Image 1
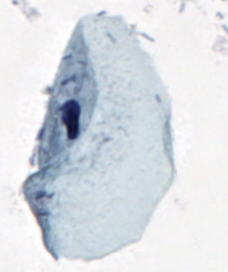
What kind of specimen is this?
Cervical cytology, Papanicolaou stain.
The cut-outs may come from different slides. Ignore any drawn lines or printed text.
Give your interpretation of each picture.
Read as intermediate squamous cell(s).
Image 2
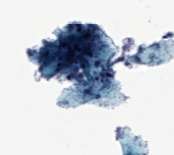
This shows shift in flora suggestive of bacterial vaginosis.
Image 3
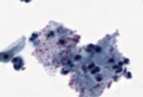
Shift in flora suggestive of bacterial vaginosis. Category: organism.
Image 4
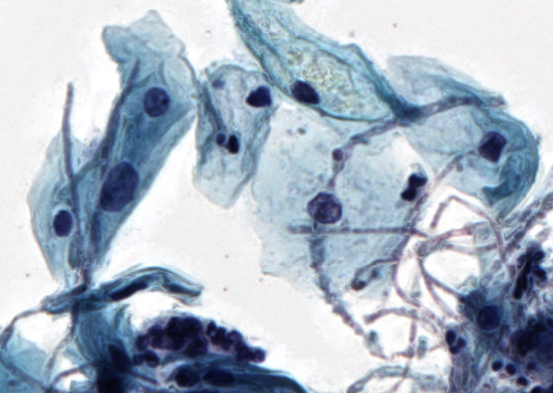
Seen here: Candida spp. (category: organism).